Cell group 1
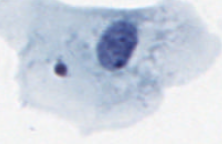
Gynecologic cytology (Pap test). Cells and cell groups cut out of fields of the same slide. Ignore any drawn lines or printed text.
Seen here: fungal organisms morphologically consistent with Candida spp. (category: organism).
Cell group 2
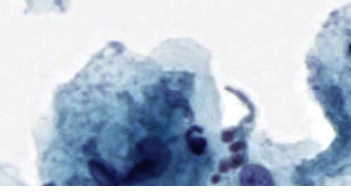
Fungal organisms morphologically consistent with Candida spp. Category: organism.
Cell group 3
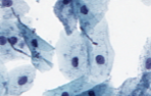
Interpretation: fungal organisms morphologically consistent with Candida spp.
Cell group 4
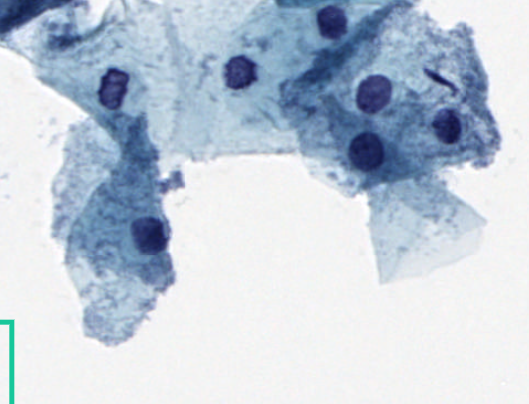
The finding here is shift in flora suggestive of bacterial vaginosis.
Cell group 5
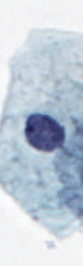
Interpretation: intermediate squamous cell(s).